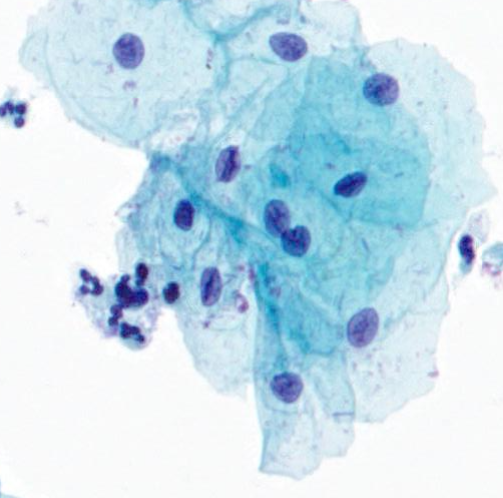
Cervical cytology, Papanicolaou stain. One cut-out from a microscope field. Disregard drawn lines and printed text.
Finding: intermediate squamous cell(s)
Category: normal cellular component